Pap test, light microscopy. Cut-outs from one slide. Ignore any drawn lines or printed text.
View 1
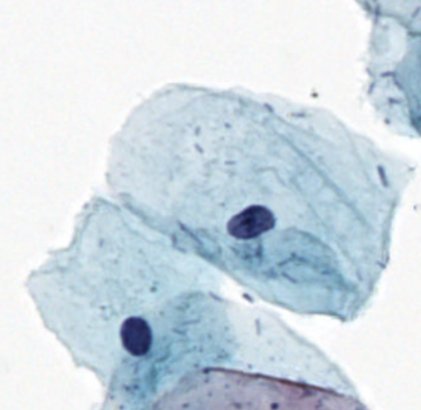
Seen here: intermediate squamous cell(s) (category: normal cellular component).
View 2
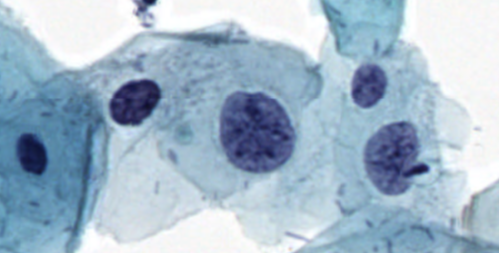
Low-grade squamous intraepithelial lesion (LSIL). Category: epithelial cell abnormality, squamous.
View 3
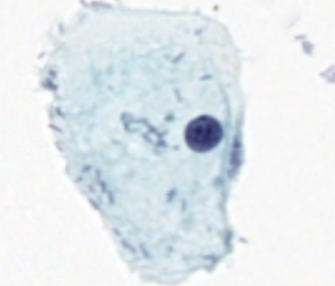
Intermediate squamous cell(s).
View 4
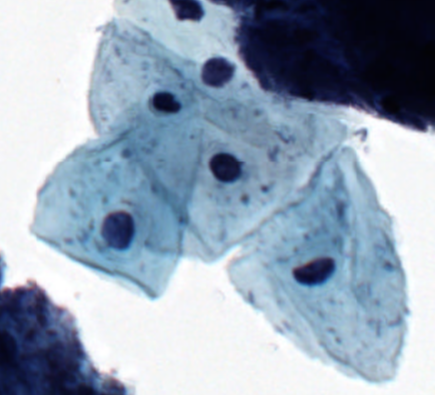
Read as intermediate squamous cell(s).
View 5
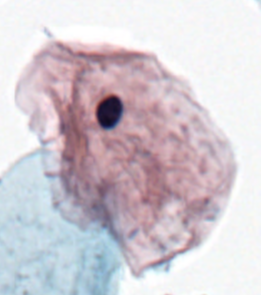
Seen here: superficial squamous cell(s) (category: normal cellular component).
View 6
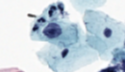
Low-grade squamous intraepithelial lesion (LSIL).
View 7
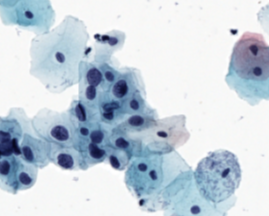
The finding here is low-grade squamous intraepithelial lesion (LSIL).
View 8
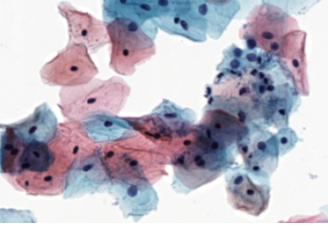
This shows superficial squamous cell(s).